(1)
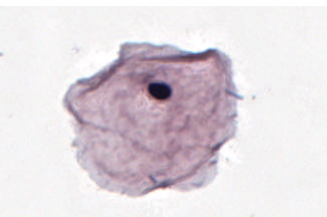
Gynecologic cytology (Pap test).
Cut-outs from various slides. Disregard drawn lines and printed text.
Interpretation: superficial squamous cell(s).
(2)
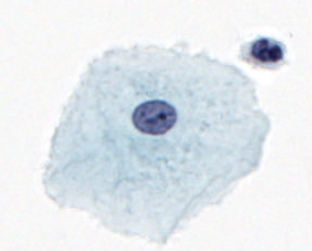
Read as intermediate squamous cell(s).
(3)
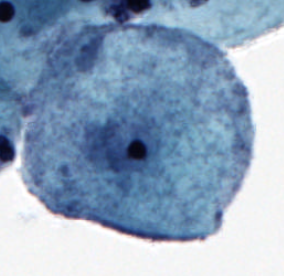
Seen here: shift in flora suggestive of bacterial vaginosis (category: organism).